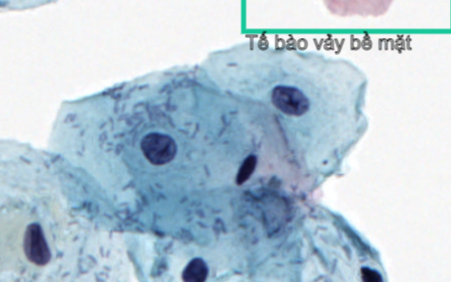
Gynecologic cytology (Pap test).
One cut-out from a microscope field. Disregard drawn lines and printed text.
Finding: intermediate squamous cell(s)
Category: normal cellular component